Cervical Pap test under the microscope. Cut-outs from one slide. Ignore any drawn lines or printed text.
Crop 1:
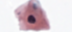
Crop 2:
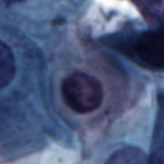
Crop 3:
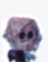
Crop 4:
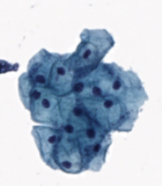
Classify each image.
Crop 1: ASC-US
Crop 2: ASC-US
Crop 3: superficial squamous cell(s)
Crop 4: intermediate squamous cell(s)